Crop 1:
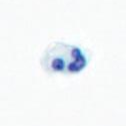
Cervical cytology, Papanicolaou stain.
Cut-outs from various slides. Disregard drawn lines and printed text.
The finding here is neutrophil(s).
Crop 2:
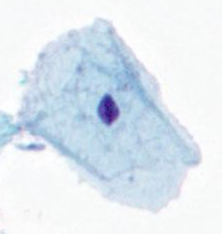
Intermediate squamous cell(s).
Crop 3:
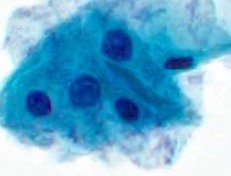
The finding here is intermediate squamous cell(s).
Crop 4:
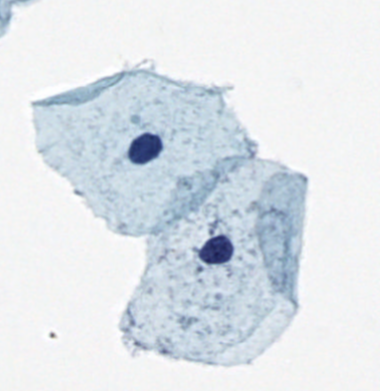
This shows superficial squamous cell(s).
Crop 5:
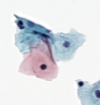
Interpretation: superficial squamous cell(s).